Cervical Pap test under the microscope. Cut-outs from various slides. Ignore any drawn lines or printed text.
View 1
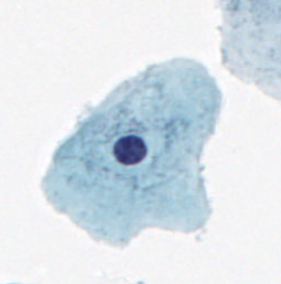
Interpretation: shift in flora suggestive of bacterial vaginosis.
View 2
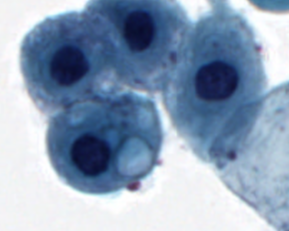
This shows parabasal cell(s).
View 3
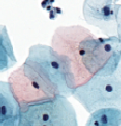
Seen here: superficial squamous cell(s) (category: normal cellular component).